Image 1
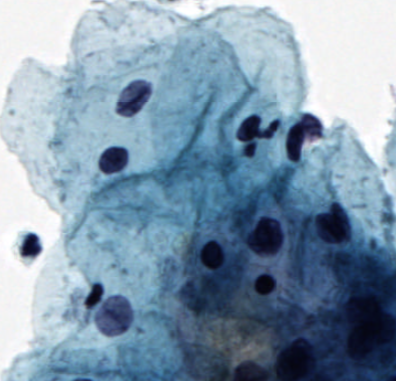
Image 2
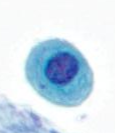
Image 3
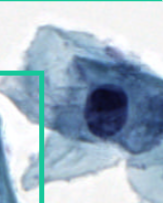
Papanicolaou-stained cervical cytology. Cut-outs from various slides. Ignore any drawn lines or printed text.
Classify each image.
Image 1: intermediate squamous cell(s)
Image 2: squamous metaplasia
Image 3: ASC-US